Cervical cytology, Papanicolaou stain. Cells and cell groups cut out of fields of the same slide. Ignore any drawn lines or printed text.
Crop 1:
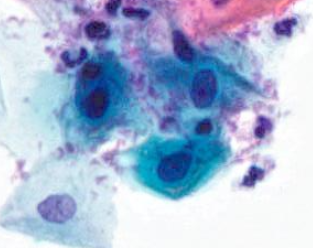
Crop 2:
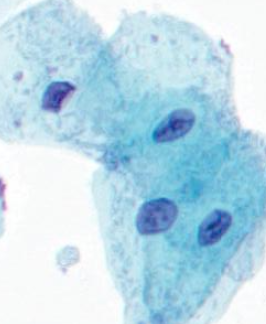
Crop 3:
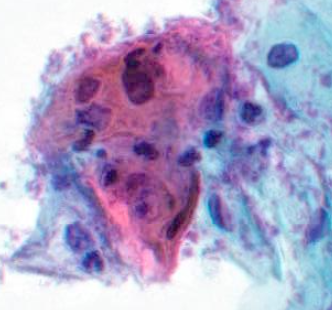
Crop 1: LSIL
Crop 2: Gardnerella vaginalis
Crop 3: keratotic change